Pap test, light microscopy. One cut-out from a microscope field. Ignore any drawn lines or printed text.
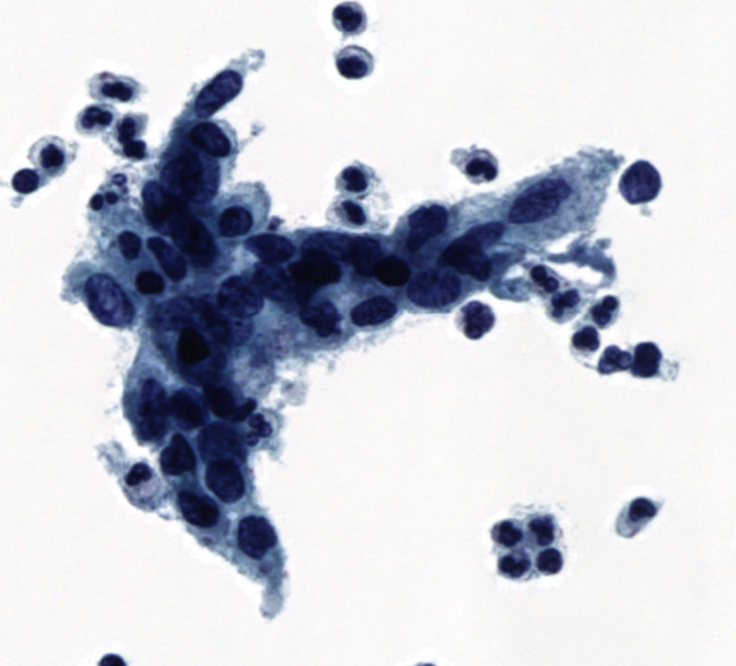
Interpretation: HSIL.